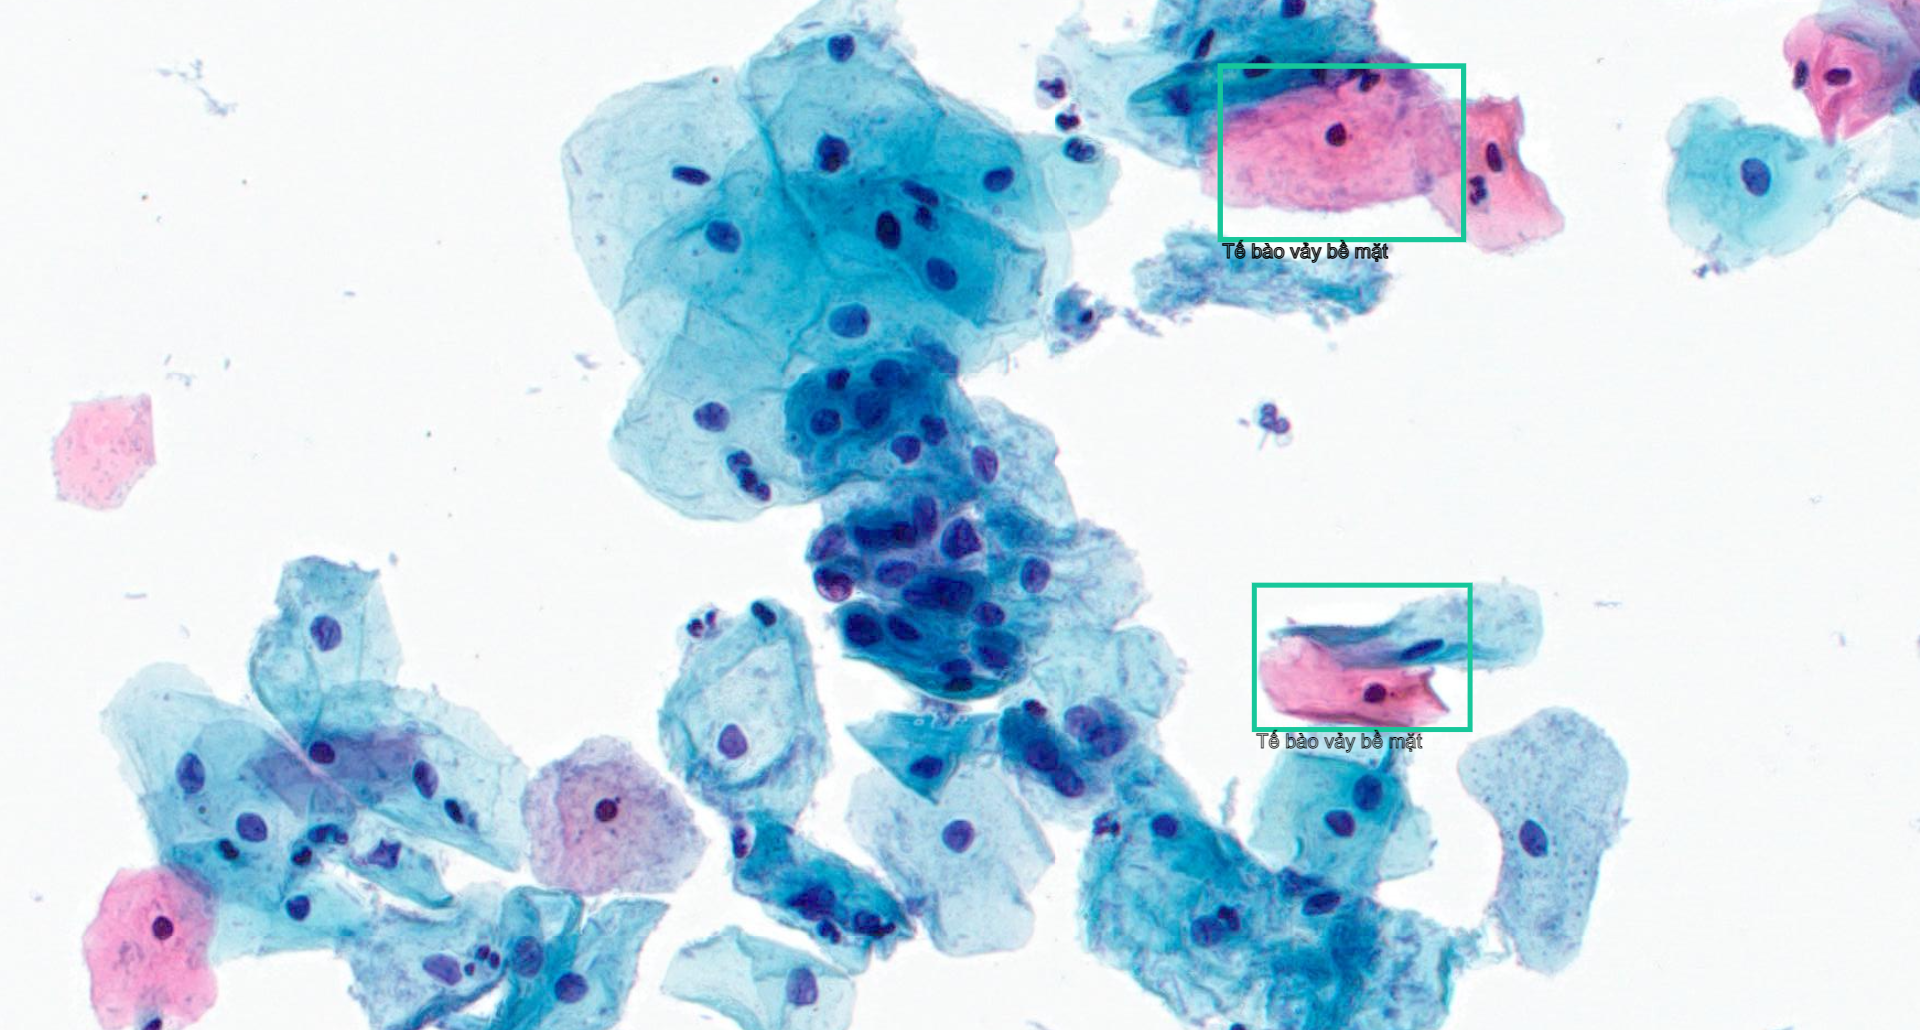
Gynecologic cytology (Pap test).
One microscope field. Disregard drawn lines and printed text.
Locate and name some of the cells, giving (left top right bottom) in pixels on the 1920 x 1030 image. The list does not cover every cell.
- (643 601 829 803): squamous cell(s) with a perinuclear halo
- (756 324 1193 834): atypical squamous cells, cannot exclude HSIL (ASC-H)
- (983 673 1146 799): ASC-US
- (1196 58 1606 300): superficial squamous cell(s)
- (1220 66 1464 240): superficial squamous cell(s)
- (1254 585 1470 730): superficial squamous cell(s)